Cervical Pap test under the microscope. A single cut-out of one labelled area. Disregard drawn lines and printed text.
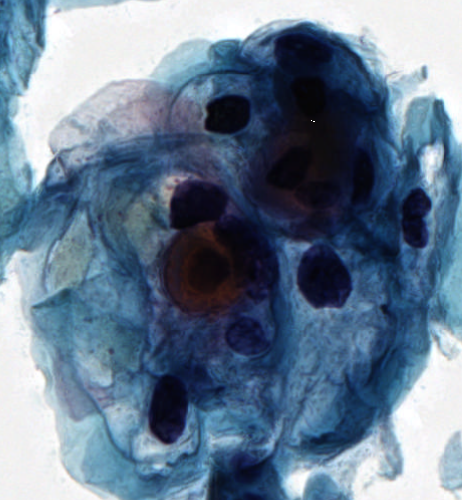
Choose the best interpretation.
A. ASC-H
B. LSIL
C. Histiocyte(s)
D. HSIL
B. LSIL